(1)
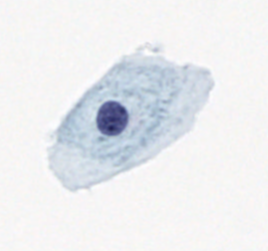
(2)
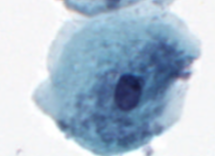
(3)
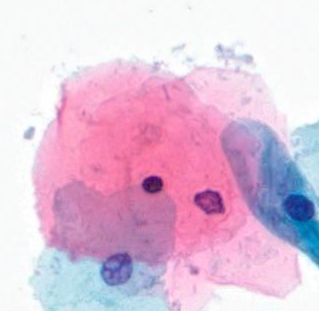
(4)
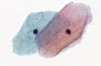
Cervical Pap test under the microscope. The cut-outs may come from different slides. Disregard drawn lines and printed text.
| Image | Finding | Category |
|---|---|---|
| 1 | intermediate squamous cell(s) | normal cellular component |
| 2 | intermediate squamous cell(s) | normal cellular component |
| 3 | superficial squamous cell(s) | normal cellular component |
| 4 | superficial squamous cell(s) | normal cellular component |